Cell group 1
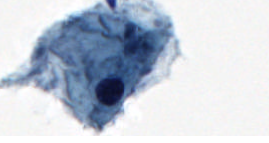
Pap test, light microscopy.
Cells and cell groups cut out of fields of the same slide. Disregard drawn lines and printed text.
This shows intermediate squamous cell(s).
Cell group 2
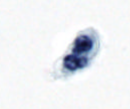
Polymorphonuclear neutrophil(s).